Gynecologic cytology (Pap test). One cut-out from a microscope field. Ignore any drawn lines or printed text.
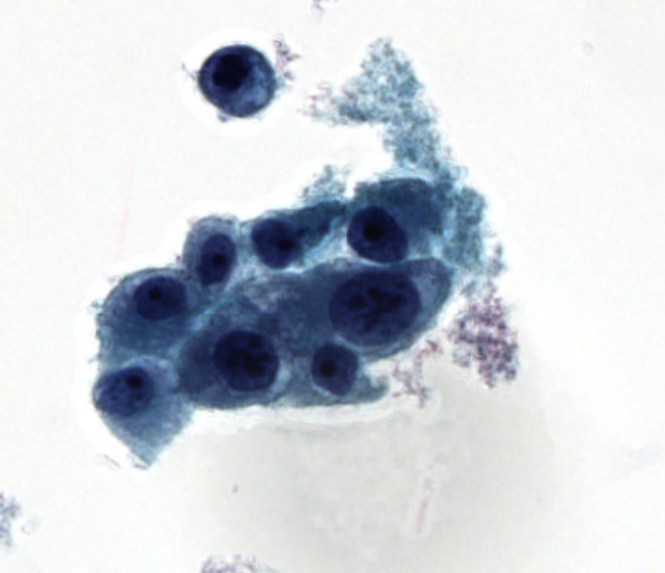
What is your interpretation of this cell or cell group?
Atypical glandular cells, not otherwise specified (AGC-NOS). Category: epithelial cell abnormality, glandular.